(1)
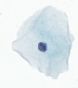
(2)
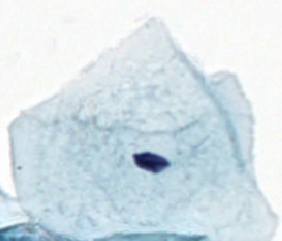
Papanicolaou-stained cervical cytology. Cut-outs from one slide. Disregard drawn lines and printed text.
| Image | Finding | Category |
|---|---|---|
| 1 | superficial squamous cell(s) | normal cellular component |
| 2 | intermediate squamous cell(s) | normal cellular component |